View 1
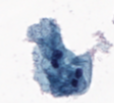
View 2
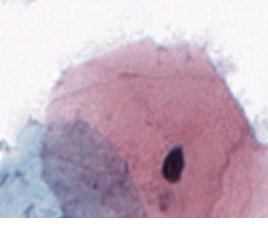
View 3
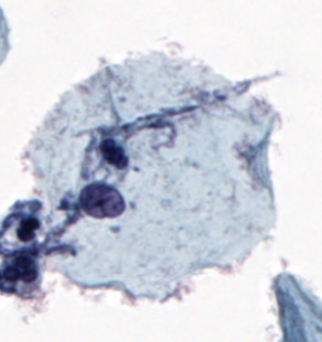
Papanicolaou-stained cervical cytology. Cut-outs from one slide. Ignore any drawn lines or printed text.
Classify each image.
View 1: intermediate squamous cell(s)
View 2: superficial squamous cell(s)
View 3: intermediate squamous cell(s)